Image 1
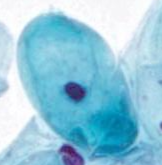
Cervical Pap test under the microscope.
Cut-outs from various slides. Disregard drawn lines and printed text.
Intermediate squamous cell(s).
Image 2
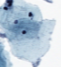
Superficial squamous cell(s). Category: normal cellular component.
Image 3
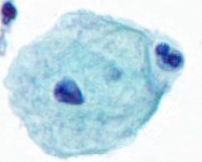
This shows intermediate squamous cell(s).
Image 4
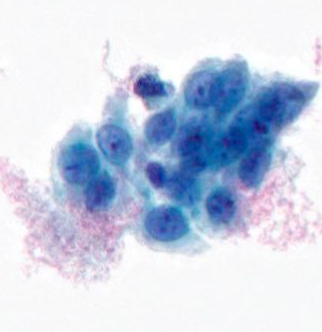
Seen here: HSIL (category: epithelial cell abnormality, squamous).
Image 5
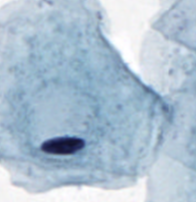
Interpretation: superficial squamous cell(s).
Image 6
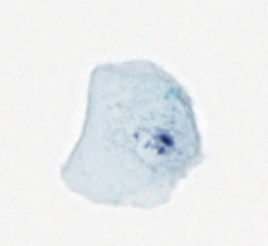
This shows superficial squamous cell(s).